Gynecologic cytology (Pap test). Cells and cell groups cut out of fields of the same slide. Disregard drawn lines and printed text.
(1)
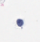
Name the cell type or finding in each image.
Interpretation: lymphocyte(s).
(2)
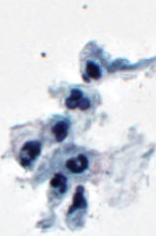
The finding here is polymorphonuclear neutrophil(s).
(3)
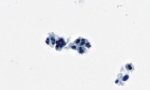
Interpretation: polymorphonuclear neutrophil(s).